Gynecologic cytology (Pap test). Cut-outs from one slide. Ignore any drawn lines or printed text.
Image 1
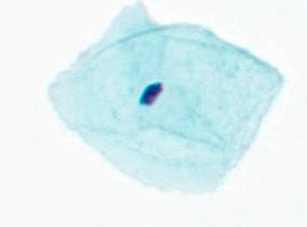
Superficial squamous cell(s).
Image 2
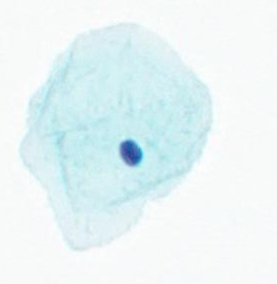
Seen here: intermediate squamous cell(s) (category: normal cellular component).
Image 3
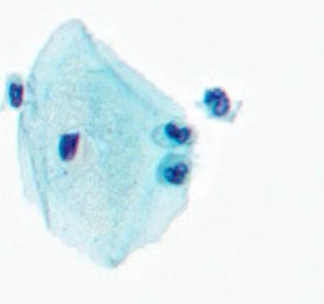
Interpretation: intermediate squamous cell(s).
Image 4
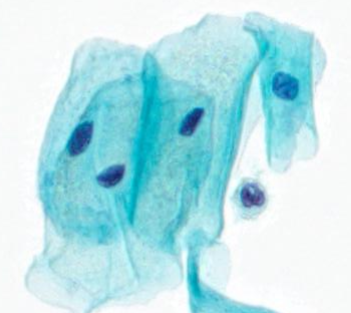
This shows intermediate squamous cell(s).
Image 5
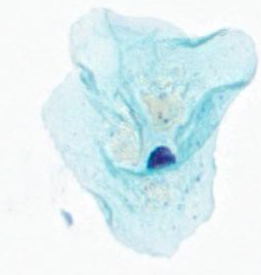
This shows intermediate squamous cell(s).
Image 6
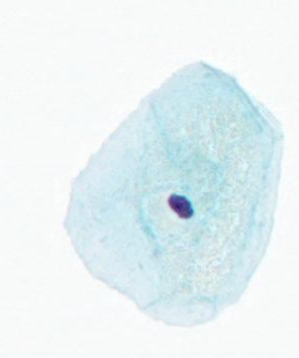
Superficial squamous cell(s). Category: normal cellular component.
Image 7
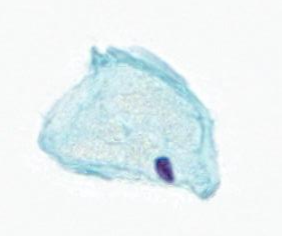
Interpretation: superficial squamous cell(s).
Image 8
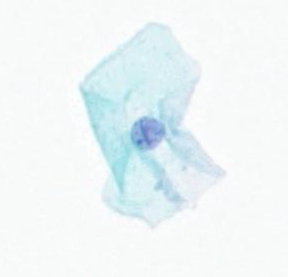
Intermediate squamous cell(s). Category: normal cellular component.